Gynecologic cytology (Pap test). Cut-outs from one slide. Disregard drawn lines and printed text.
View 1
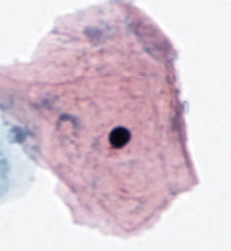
Superficial squamous cell(s). Category: normal cellular component.
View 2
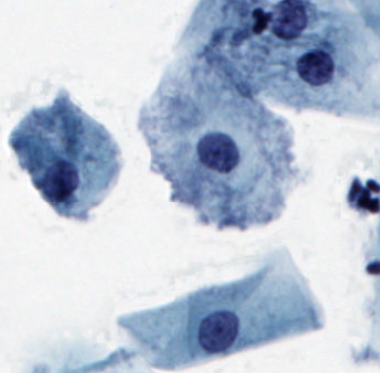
This shows Gardnerella vaginalis (shift in flora suggestive of bacterial vaginosis).
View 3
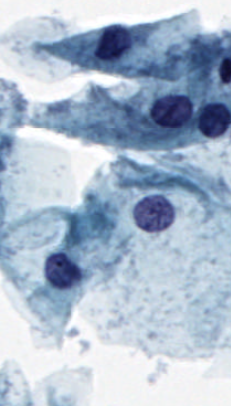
Intermediate squamous cell(s).